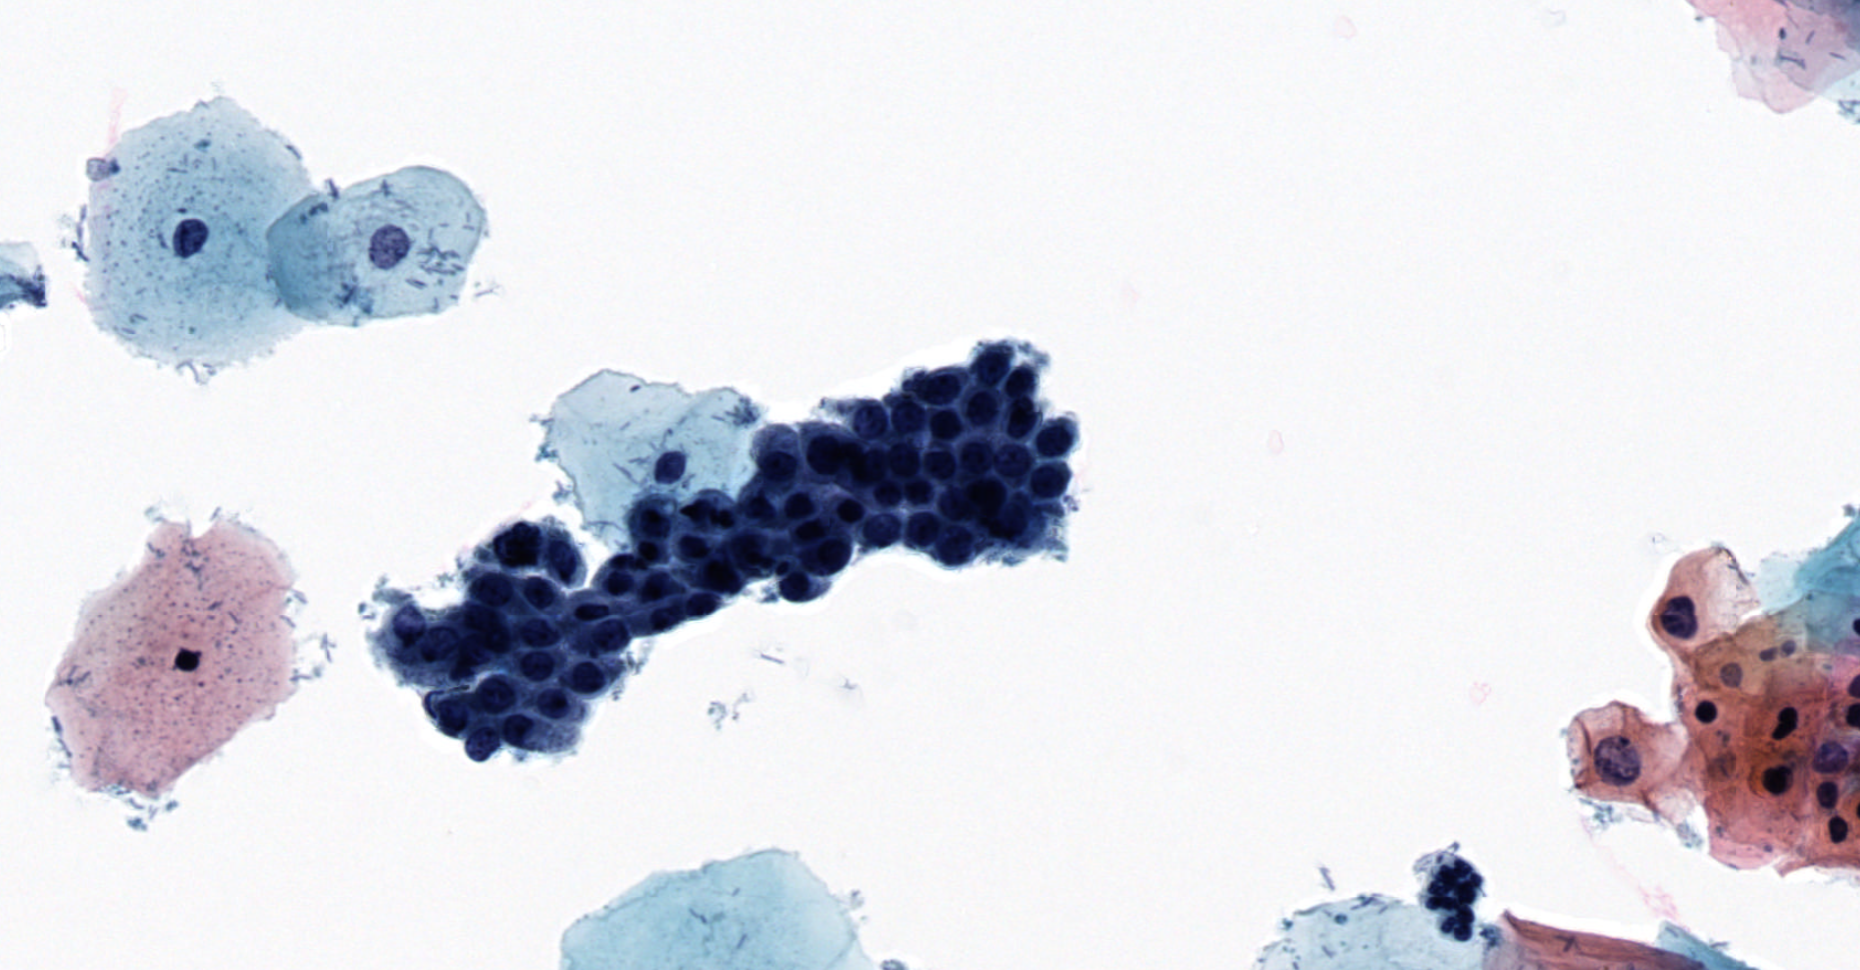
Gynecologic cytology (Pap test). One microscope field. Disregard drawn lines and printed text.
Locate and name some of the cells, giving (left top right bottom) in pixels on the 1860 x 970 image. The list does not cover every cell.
Superficial squamous cell(s) at (57 501 321 831)
Intermediate squamous cell(s) at (63 95 496 372)
Endocervical cell(s) at (367 340 1112 807)